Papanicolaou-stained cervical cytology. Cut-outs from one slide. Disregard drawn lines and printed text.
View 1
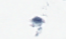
Trichomonas vaginalis. Category: organism.
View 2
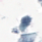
Seen here: Trichomonas vaginalis (category: organism).
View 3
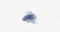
Trichomonas vaginalis.
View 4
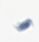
Trichomonas vaginalis. Category: organism.
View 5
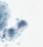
This shows Trichomonas vaginalis.